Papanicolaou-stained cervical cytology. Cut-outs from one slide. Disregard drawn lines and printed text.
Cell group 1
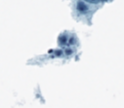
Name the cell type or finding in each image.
Trichomonas vaginalis.
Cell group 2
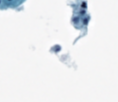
Seen here: Trichomonas vaginalis (category: organism).
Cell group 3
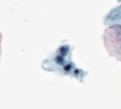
Trichomonas vaginalis. Category: organism.
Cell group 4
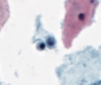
Seen here: Trichomonas vaginalis (category: organism).
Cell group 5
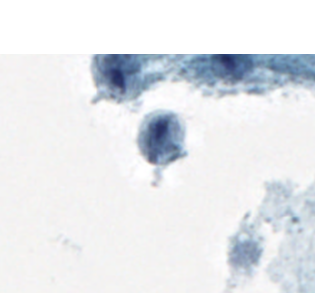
Trichomonas vaginalis.
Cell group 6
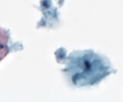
Interpretation: Trichomonas vaginalis.
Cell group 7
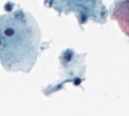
Read as Trichomonas vaginalis.
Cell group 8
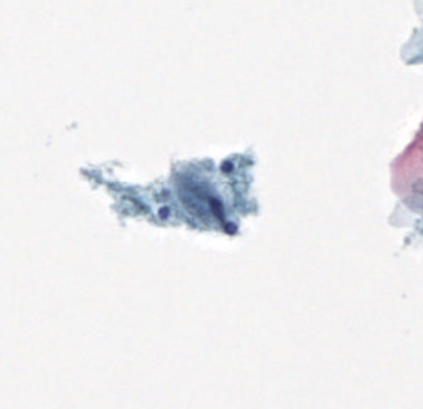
Interpretation: Trichomonas vaginalis.